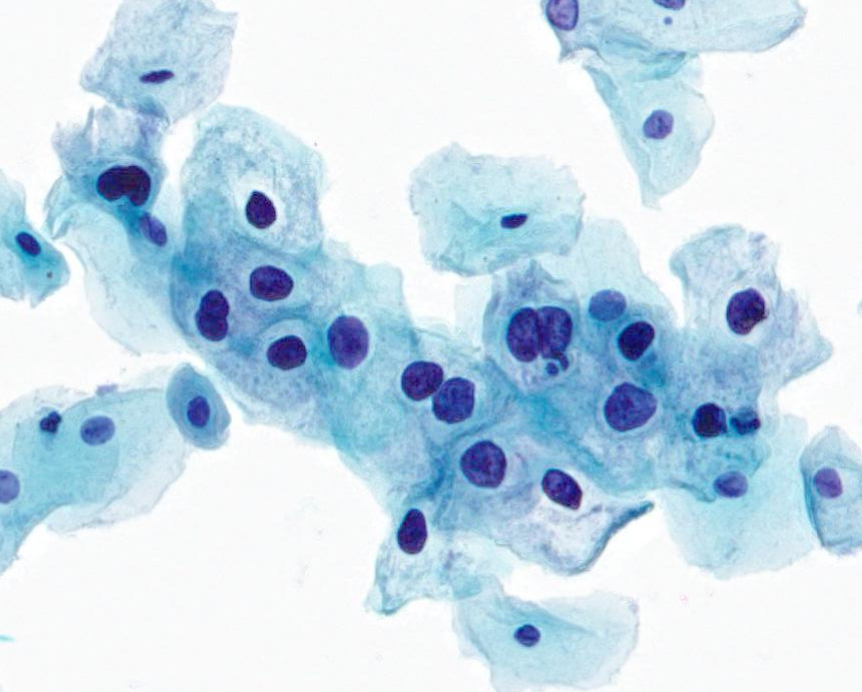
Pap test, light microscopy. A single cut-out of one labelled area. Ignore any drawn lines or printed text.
This shows low-grade squamous intraepithelial lesion (LSIL).